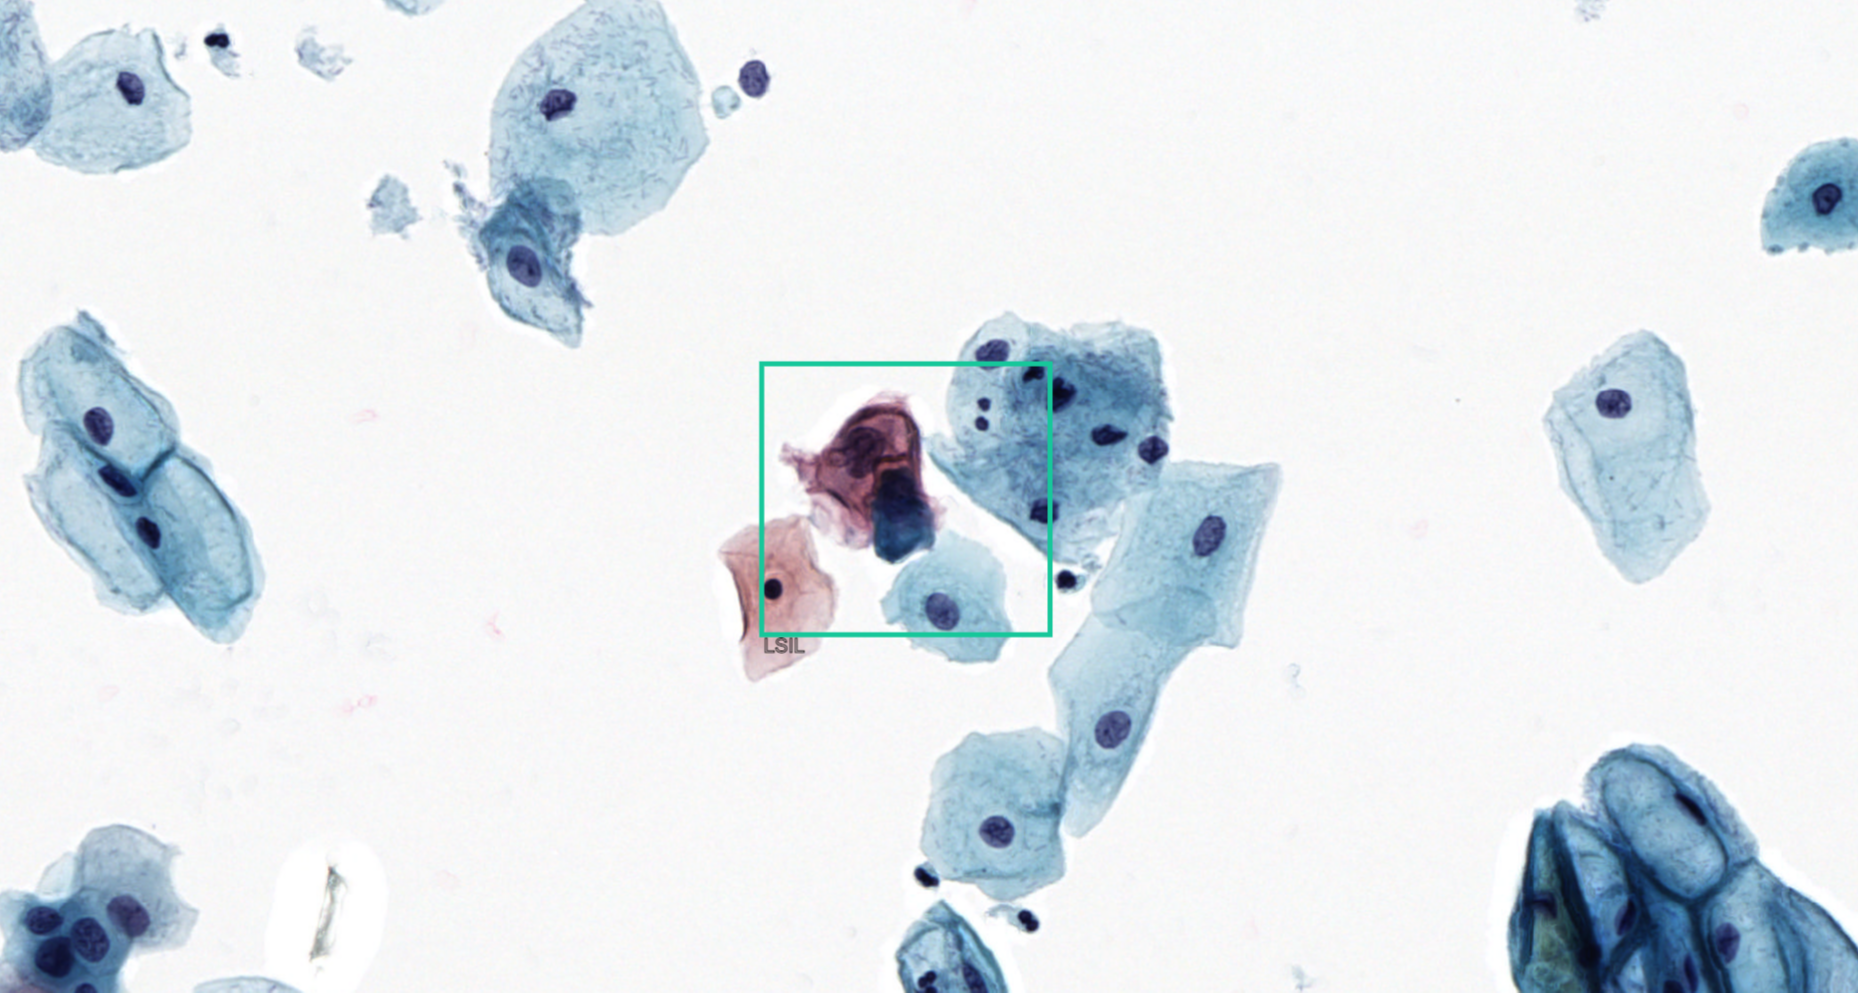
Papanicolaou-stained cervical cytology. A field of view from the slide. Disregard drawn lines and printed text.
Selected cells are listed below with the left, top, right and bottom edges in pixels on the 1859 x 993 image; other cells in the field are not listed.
1. Intermediate squamous cell(s): left=0, top=795, right=249, bottom=993
2. Intermediate squamous cell(s): left=24, top=314, right=325, bottom=670
3. Neutrophil(s): left=183, top=15, right=258, bottom=80
4. Intermediate squamous cell(s): left=367, top=0, right=758, bottom=352
5. LSIL: left=762, top=364, right=1051, bottom=635
6. Intermediate squamous cell(s): left=891, top=670, right=1164, bottom=965
7. Intermediate squamous cell(s): left=1520, top=297, right=1745, bottom=609
8. Intermediate squamous cell(s): left=1739, top=61, right=1859, bottom=275